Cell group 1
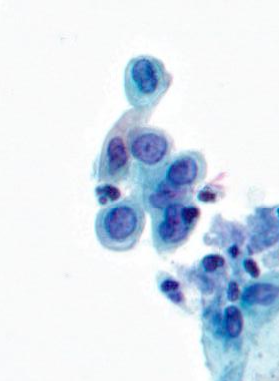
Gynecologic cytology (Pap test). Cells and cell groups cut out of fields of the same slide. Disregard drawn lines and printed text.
HSIL.
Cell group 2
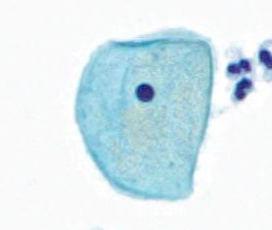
Read as superficial squamous cell(s).
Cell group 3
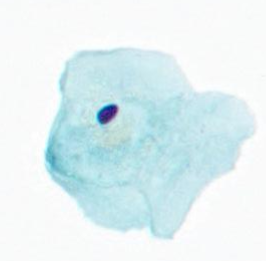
This shows superficial squamous cell(s).
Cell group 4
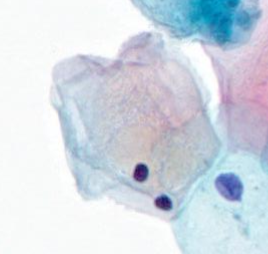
Interpretation: superficial squamous cell(s).